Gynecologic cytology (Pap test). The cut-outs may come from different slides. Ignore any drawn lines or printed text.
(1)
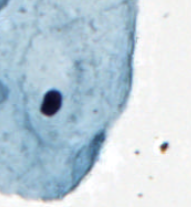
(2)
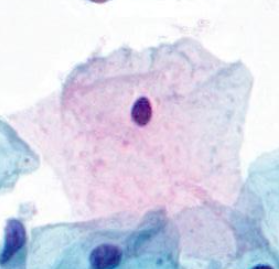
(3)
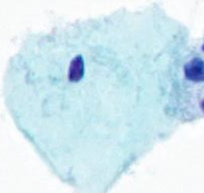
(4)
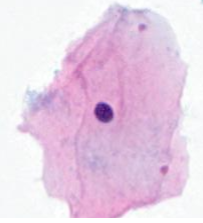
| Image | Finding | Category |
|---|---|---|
| 1 | superficial squamous cell(s) | normal cellular component |
| 2 | superficial squamous cell(s) | normal cellular component |
| 3 | superficial squamous cell(s) | normal cellular component |
| 4 | superficial squamous cell(s) | normal cellular component |